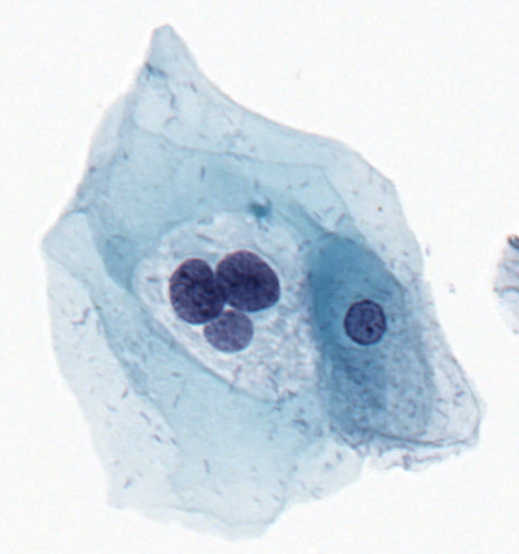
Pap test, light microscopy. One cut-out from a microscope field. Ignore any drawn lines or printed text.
LSIL. Category: epithelial cell abnormality, squamous.